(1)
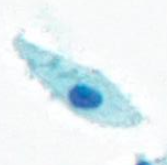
Cervical cytology, Papanicolaou stain.
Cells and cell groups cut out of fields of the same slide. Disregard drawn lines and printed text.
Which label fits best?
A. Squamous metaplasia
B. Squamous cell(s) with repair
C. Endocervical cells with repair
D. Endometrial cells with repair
A. Squamous metaplasia
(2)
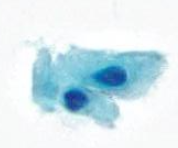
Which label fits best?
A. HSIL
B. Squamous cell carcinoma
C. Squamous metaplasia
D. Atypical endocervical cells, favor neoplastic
C. Squamous metaplasia